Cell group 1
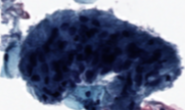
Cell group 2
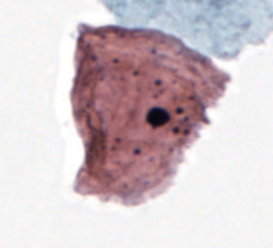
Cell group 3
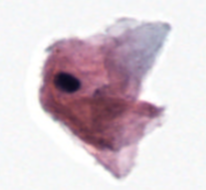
Gynecologic cytology (Pap test).
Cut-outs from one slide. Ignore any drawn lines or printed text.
Cell group 1: endocervical cell(s)
Cell group 2: superficial squamous cell(s)
Cell group 3: superficial squamous cell(s)